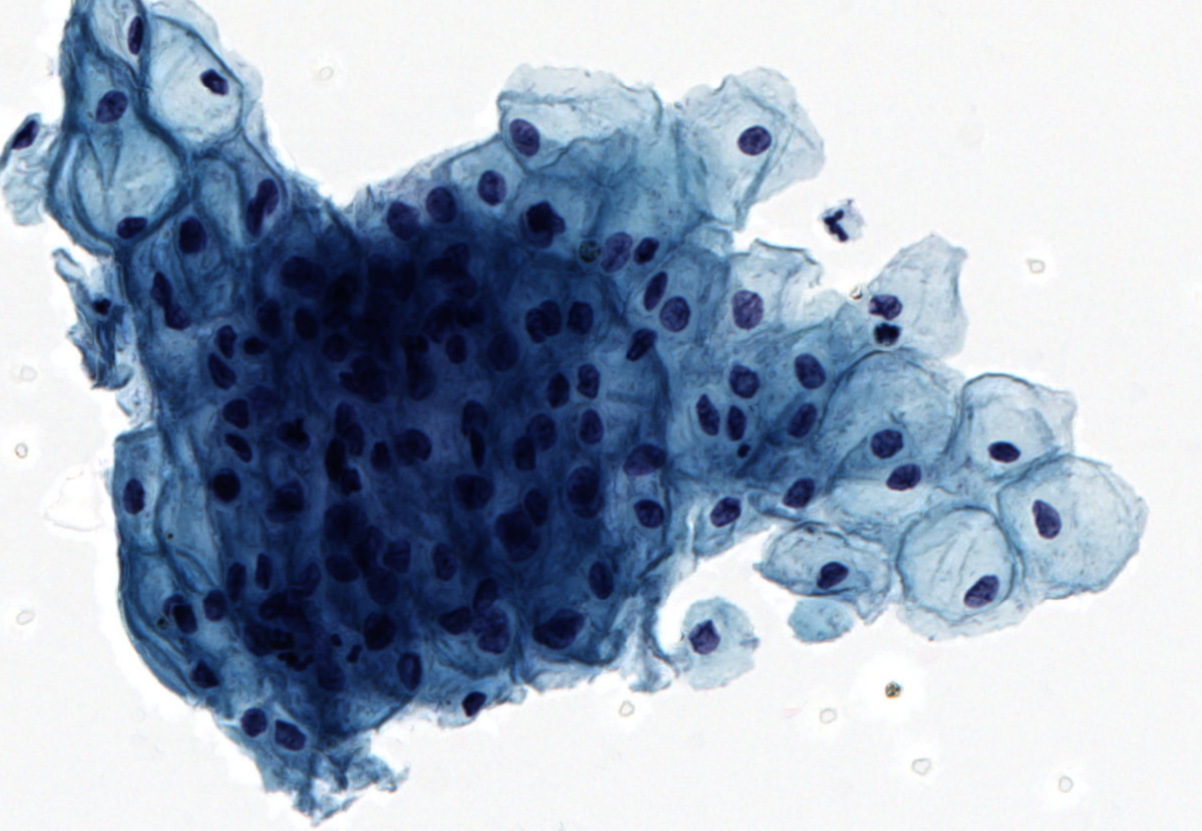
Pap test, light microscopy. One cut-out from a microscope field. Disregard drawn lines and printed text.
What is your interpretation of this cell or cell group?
The finding here is intermediate squamous cell(s).